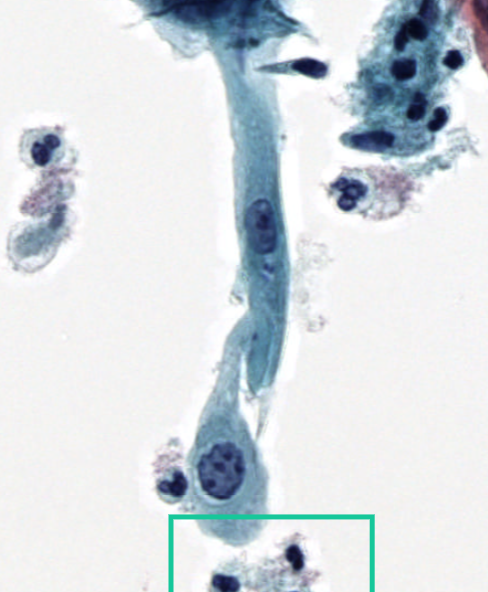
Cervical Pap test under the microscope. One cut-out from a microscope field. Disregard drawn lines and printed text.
Finding: squamous metaplasia
Category: non-neoplastic finding